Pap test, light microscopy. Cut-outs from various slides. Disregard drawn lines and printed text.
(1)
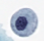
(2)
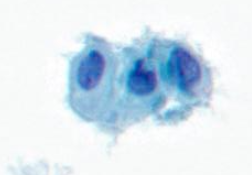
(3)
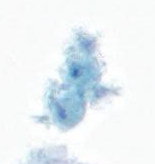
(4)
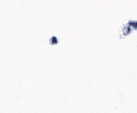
{"image_1": "ASC-H", "image_2": "parabasal cell(s)", "image_3": "Trichomonas vaginalis", "image_4": "neutrophil(s)"}